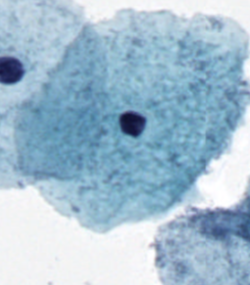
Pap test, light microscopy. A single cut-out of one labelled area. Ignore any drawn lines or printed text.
Read as superficial squamous cell(s).